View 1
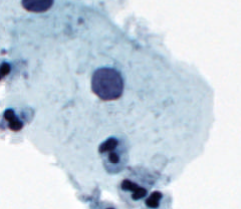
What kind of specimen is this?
Cervical Pap test under the microscope.
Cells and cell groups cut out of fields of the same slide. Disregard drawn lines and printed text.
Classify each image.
Read as intermediate squamous cell(s).
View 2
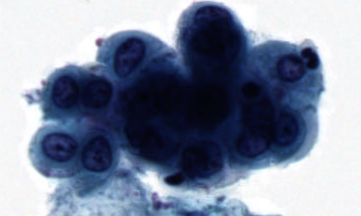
Interpretation: squamous metaplasia.
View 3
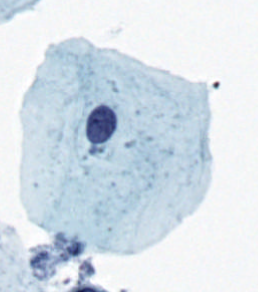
Interpretation: intermediate squamous cell(s).
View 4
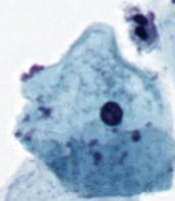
Read as superficial squamous cell(s).